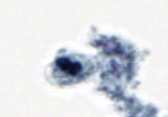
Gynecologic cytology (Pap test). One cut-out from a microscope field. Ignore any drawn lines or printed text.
Read as polymorphonuclear neutrophil(s).